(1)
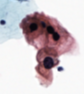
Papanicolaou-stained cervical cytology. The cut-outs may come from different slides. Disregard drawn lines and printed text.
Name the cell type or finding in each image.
This shows LSIL.
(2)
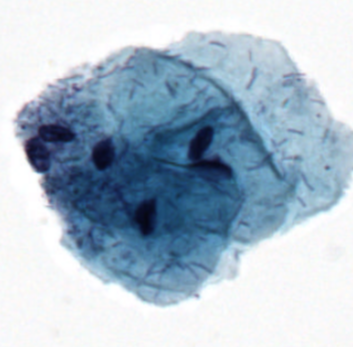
Read as superficial squamous cell(s).
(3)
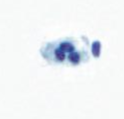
Interpretation: neutrophil(s).
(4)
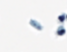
Interpretation: Trichomonas vaginalis.